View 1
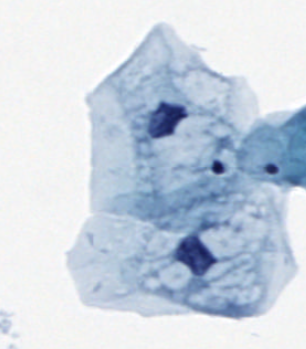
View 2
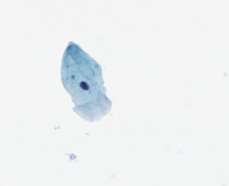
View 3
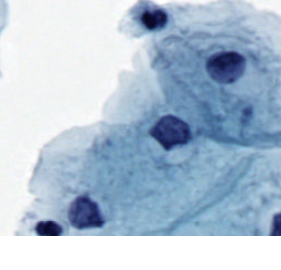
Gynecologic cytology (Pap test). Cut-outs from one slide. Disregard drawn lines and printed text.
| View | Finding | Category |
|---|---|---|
| 1 | intermediate squamous cell(s) | normal cellular component |
| 2 | superficial squamous cell(s) | normal cellular component |
| 3 | intermediate squamous cell(s) | normal cellular component |